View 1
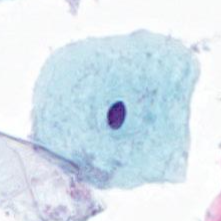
Cervical cytology, Papanicolaou stain.
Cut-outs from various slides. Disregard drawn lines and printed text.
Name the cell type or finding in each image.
Interpretation: superficial squamous cell(s).
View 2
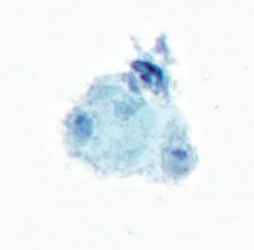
Read as Trichomonas vaginalis.
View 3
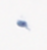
Seen here: Trichomonas vaginalis (category: organism).
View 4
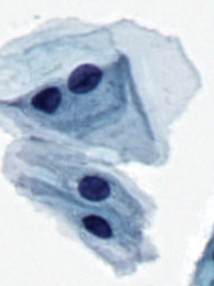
Interpretation: intermediate squamous cell(s).